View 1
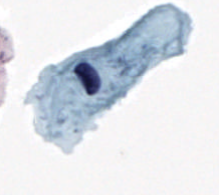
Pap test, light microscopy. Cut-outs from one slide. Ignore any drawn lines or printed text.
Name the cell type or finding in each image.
Superficial squamous cell(s). Category: normal cellular component.
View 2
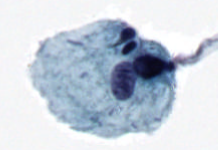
Intermediate squamous cell(s). Category: normal cellular component.
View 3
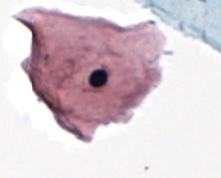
Read as superficial squamous cell(s).
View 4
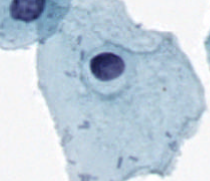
Seen here: intermediate squamous cell(s) (category: normal cellular component).